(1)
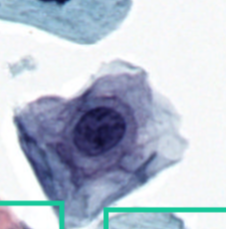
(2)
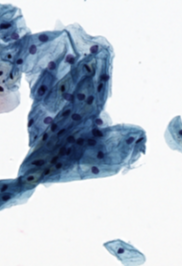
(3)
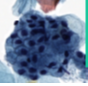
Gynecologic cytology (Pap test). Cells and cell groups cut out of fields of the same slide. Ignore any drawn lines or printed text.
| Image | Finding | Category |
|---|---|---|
| 1 | LSIL | epithelial cell abnormality, squamous |
| 2 | intermediate squamous cell(s) | normal cellular component |
| 3 | atypical squamous cells of undetermined significance (ASC-US) | epithelial cell abnormality, squamous |